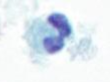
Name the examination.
Papanicolaou-stained cervical cytology.
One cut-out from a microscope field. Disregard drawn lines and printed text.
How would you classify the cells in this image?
Polymorphonuclear neutrophil(s).